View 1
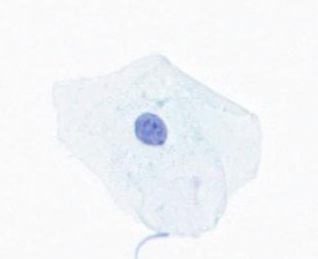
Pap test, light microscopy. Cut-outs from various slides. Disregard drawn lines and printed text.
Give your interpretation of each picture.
Intermediate squamous cell(s).
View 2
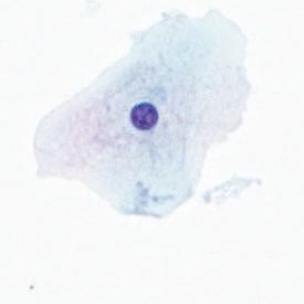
The finding here is intermediate squamous cell(s).
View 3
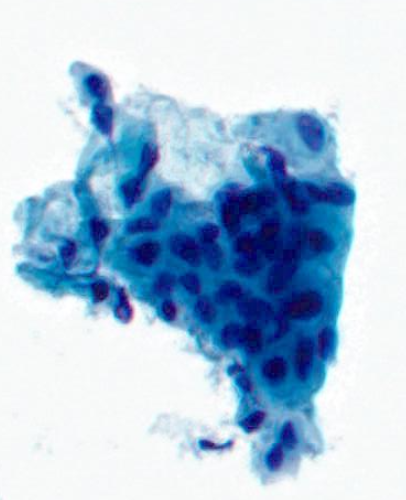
Parabasal cell(s). Category: normal cellular component.
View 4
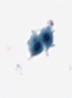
Interpretation: squamous metaplasia.
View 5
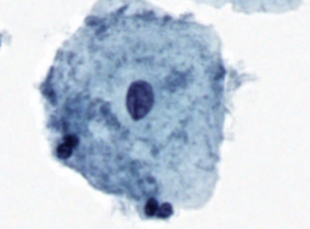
Intermediate squamous cell(s). Category: normal cellular component.